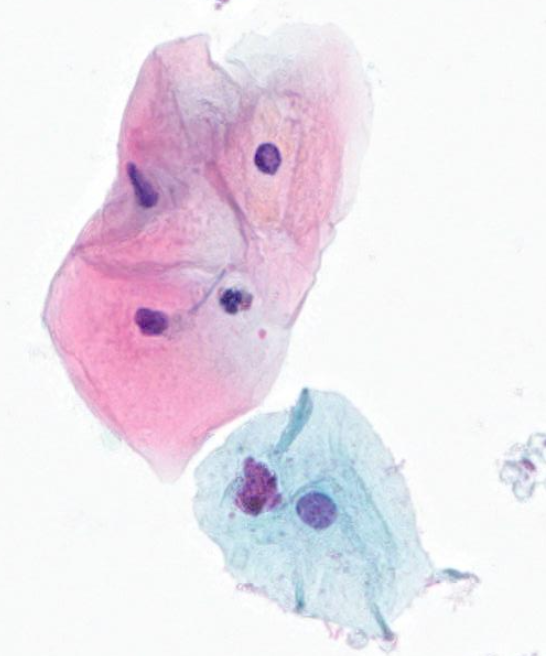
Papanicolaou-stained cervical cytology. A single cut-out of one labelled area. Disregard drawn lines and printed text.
{"finding": "superficial squamous cell(s)", "category": "normal cellular component"}